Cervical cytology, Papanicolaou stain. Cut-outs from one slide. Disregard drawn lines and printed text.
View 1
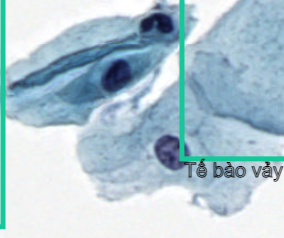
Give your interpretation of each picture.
This shows intermediate squamous cell(s).
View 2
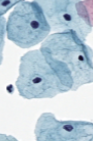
Seen here: intermediate squamous cell(s) (category: normal cellular component).
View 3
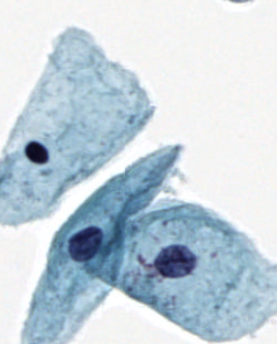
Intermediate squamous cell(s).